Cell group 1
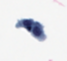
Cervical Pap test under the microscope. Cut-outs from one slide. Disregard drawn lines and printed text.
Finding: squamous metaplasia
Category: non-neoplastic finding
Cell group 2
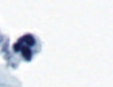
Finding: neutrophil(s)
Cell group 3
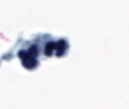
Finding: neutrophil(s)
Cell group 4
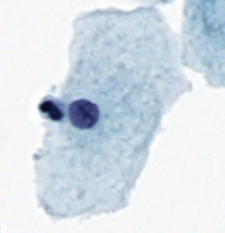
Finding: superficial squamous cell(s)
Category: normal cellular component
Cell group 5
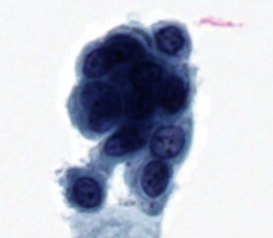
Finding: squamous metaplasia
Category: non-neoplastic finding
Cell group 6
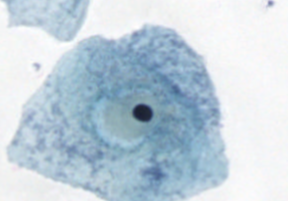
Finding: superficial squamous cell(s)
Category: normal cellular component